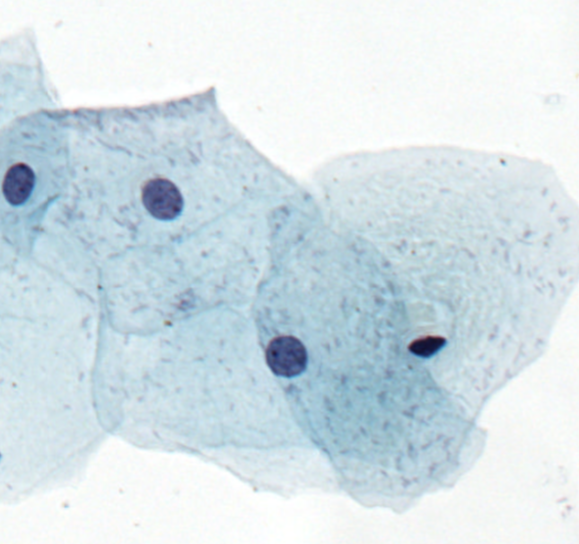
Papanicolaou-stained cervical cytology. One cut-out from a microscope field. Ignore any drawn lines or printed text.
Finding: intermediate squamous cell(s)
Category: normal cellular component